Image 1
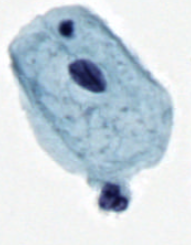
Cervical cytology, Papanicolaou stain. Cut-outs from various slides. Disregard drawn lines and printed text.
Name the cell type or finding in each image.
Seen here: intermediate squamous cell(s) (category: normal cellular component).
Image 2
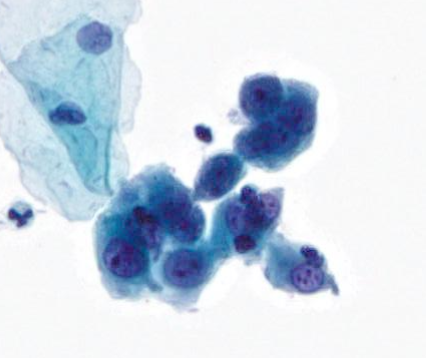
Seen here: endocervical cells with repair (category: non-neoplastic finding).
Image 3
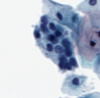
This shows intermediate squamous cell(s).
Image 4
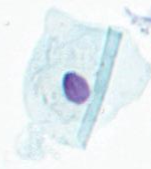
Read as intermediate squamous cell(s).